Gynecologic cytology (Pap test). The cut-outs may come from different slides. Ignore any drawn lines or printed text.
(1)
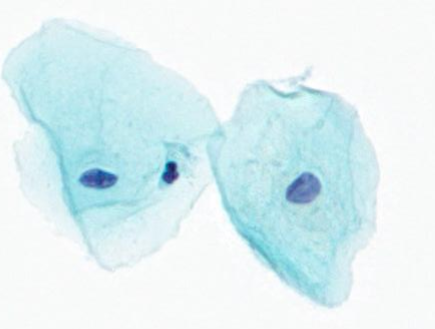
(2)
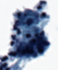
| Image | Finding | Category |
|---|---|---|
| 1 | intermediate squamous cell(s) | normal cellular component |
| 2 | neutrophil(s) | - |